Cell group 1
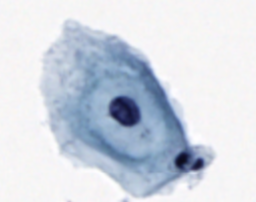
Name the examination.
Papanicolaou-stained cervical cytology.
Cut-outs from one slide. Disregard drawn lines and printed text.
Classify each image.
This shows intermediate squamous cell(s).
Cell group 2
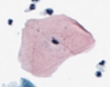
Interpretation: superficial squamous cell(s).
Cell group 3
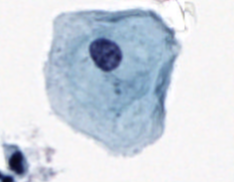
Intermediate squamous cell(s).
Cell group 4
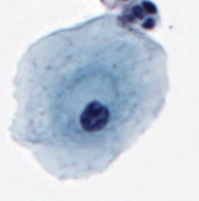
This shows intermediate squamous cell(s).
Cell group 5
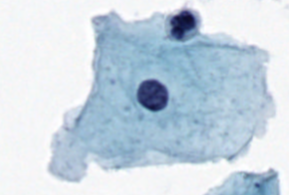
Interpretation: intermediate squamous cell(s).
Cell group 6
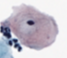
Superficial squamous cell(s). Category: normal cellular component.
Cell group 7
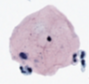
Read as superficial squamous cell(s).
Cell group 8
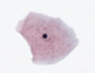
Read as superficial squamous cell(s).